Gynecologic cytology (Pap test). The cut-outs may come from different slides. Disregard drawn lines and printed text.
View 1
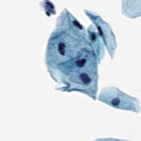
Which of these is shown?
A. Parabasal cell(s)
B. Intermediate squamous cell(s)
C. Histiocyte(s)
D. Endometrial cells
B. Intermediate squamous cell(s)
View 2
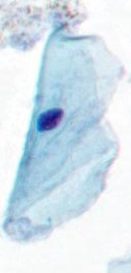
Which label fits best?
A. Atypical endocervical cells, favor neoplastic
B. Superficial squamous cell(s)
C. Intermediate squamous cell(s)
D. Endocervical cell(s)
C. Intermediate squamous cell(s)
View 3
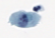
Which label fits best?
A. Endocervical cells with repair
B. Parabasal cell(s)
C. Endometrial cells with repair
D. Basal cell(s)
B. Parabasal cell(s)